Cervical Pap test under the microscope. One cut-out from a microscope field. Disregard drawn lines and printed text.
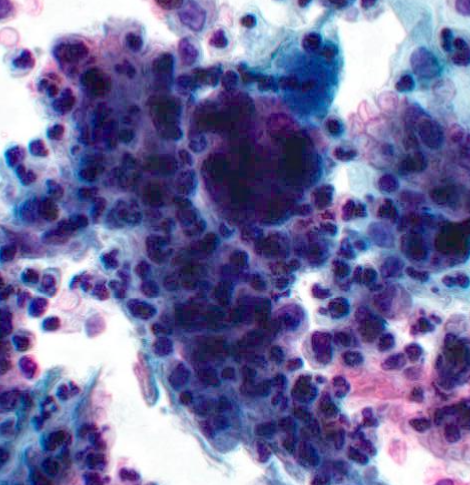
Interpretation: squamous cell carcinoma.